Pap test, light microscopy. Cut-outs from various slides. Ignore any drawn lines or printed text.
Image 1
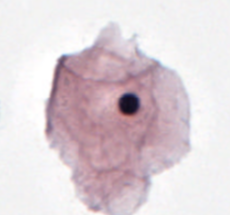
Finding: superficial squamous cell(s)
Category: normal cellular component
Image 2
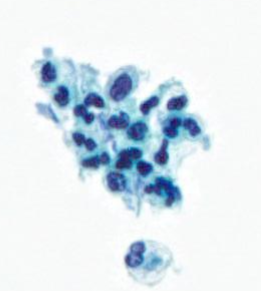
Finding: neutrophil(s)
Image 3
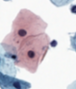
Finding: superficial squamous cell(s)
Category: normal cellular component
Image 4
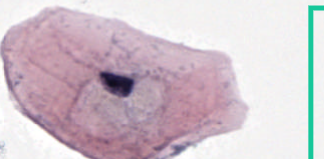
Finding: superficial squamous cell(s)
Category: normal cellular component